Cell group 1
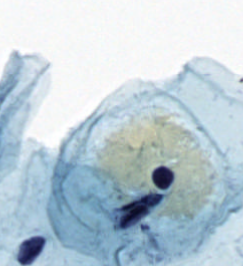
Pap test, light microscopy.
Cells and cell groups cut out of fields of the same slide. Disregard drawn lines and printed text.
Finding: intermediate squamous cell(s)
Category: normal cellular component
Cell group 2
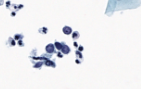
Finding: ASC-H
Category: epithelial cell abnormality, squamous
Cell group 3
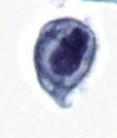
Finding: HSIL
Category: epithelial cell abnormality, squamous
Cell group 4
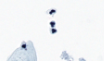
Finding: polymorphonuclear neutrophil(s)